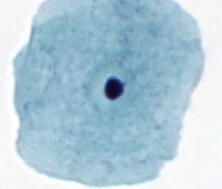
Pap test, light microscopy.
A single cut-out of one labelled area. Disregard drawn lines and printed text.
{"finding": "superficial squamous cell(s)", "category": "normal cellular component"}